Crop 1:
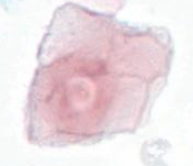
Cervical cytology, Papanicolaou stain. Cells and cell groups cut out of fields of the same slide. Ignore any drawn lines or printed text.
This shows keratotic change.
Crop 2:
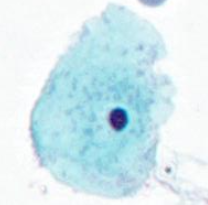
The finding here is superficial squamous cell(s).
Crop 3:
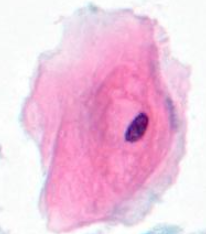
Superficial squamous cell(s).
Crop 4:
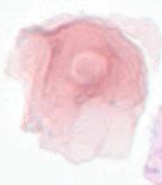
Seen here: superficial squamous cell(s) (category: normal cellular component).
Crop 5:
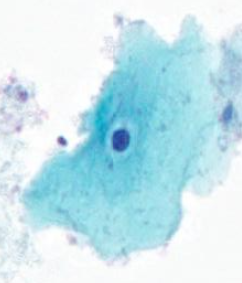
Superficial squamous cell(s).
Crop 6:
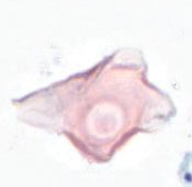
The finding here is superficial squamous cell(s).
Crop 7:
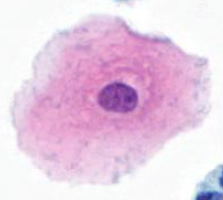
Interpretation: intermediate squamous cell(s).
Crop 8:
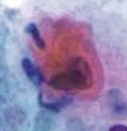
Keratotic change. Category: non-neoplastic finding.